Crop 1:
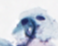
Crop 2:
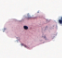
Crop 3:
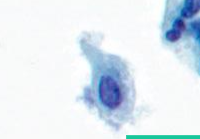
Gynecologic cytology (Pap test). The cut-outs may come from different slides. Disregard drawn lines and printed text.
Crop 1: squamous metaplasia
Crop 2: superficial squamous cell(s)
Crop 3: squamous metaplasia